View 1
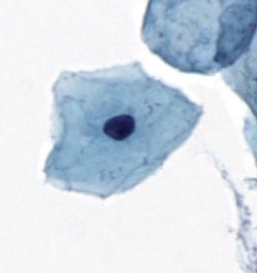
Pap test, light microscopy.
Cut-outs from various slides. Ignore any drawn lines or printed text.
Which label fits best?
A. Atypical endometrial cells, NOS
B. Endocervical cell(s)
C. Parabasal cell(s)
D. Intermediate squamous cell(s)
D. Intermediate squamous cell(s)
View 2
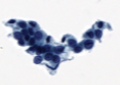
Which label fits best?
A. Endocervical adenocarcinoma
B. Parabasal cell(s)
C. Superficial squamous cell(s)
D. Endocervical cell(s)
D. Endocervical cell(s)
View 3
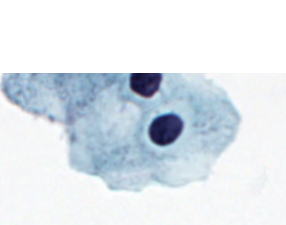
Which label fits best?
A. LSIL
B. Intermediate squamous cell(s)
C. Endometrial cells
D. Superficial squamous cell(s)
B. Intermediate squamous cell(s)